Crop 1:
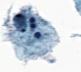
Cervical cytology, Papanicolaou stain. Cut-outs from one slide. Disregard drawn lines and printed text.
The finding here is shift in flora suggestive of bacterial vaginosis.
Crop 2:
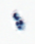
The finding here is neutrophil(s).
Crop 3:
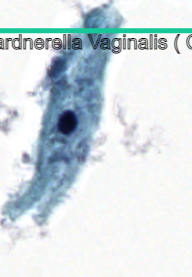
Read as shift in flora suggestive of bacterial vaginosis.
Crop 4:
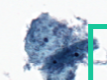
Interpretation: shift in flora suggestive of bacterial vaginosis.